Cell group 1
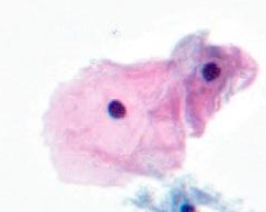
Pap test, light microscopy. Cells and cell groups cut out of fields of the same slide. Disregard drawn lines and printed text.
Superficial squamous cell(s).
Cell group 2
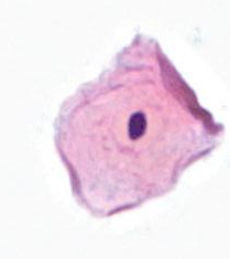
Interpretation: superficial squamous cell(s).
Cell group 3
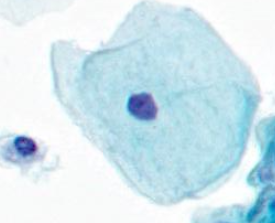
Seen here: intermediate squamous cell(s) (category: normal cellular component).
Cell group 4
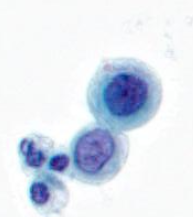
Seen here: high-grade squamous intraepithelial lesion (HSIL) (category: epithelial cell abnormality, squamous).